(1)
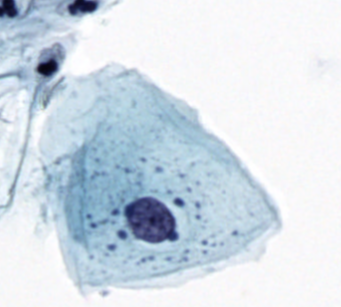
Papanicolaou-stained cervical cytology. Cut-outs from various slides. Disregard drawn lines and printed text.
Interpretation: intermediate squamous cell(s).
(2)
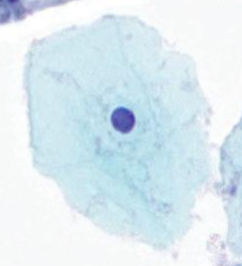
Superficial squamous cell(s). Category: normal cellular component.